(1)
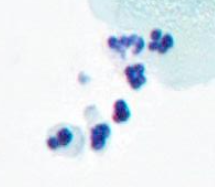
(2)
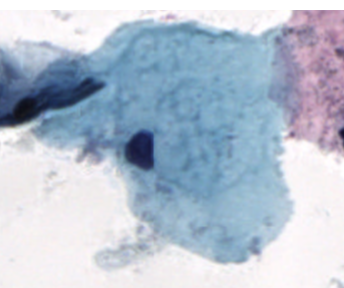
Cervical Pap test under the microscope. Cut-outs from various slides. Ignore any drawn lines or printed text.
Image 1: neutrophil(s)
Image 2: superficial squamous cell(s)